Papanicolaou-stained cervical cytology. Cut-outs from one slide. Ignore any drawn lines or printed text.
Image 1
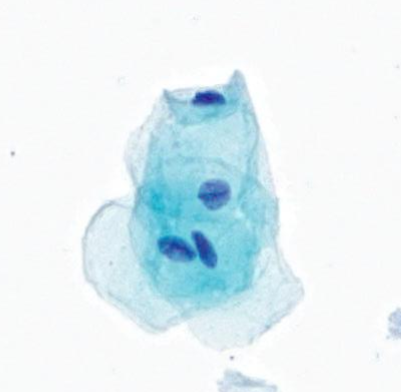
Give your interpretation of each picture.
Intermediate squamous cell(s). Category: normal cellular component.
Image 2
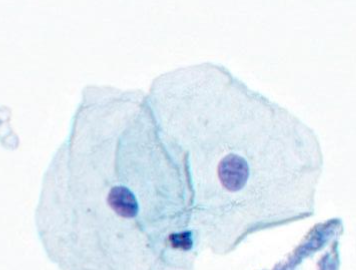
The finding here is intermediate squamous cell(s).
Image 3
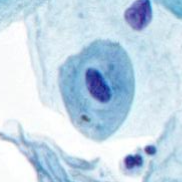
The finding here is parabasal cell(s).
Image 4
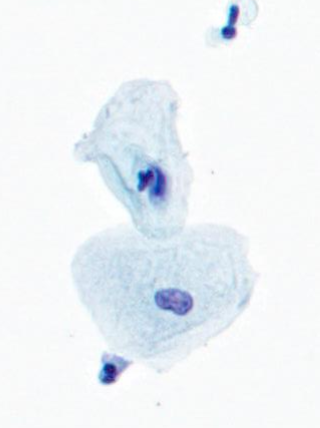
Read as intermediate squamous cell(s).
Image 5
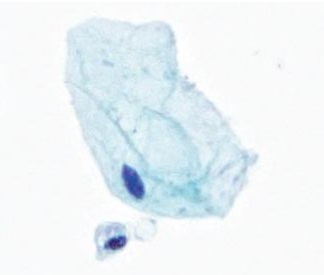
Superficial squamous cell(s).
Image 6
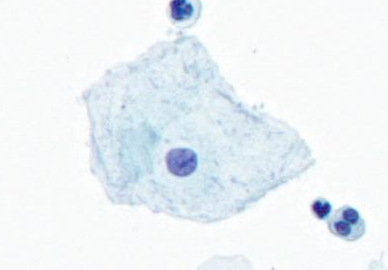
Interpretation: intermediate squamous cell(s).